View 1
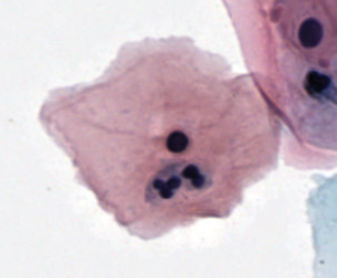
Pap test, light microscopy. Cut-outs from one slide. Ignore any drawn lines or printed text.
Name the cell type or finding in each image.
Seen here: superficial squamous cell(s) (category: normal cellular component).
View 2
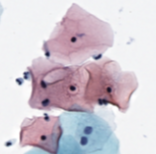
Interpretation: superficial squamous cell(s).